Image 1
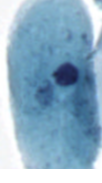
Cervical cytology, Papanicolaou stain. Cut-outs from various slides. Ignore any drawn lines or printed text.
Interpretation: superficial squamous cell(s).
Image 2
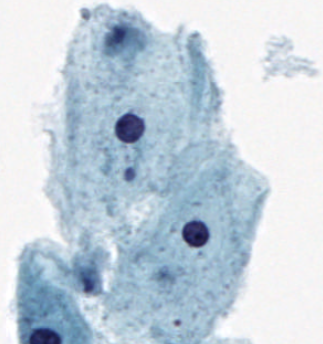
This shows Gardnerella vaginalis.
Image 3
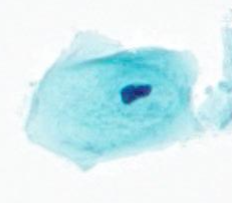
Seen here: superficial squamous cell(s) (category: normal cellular component).
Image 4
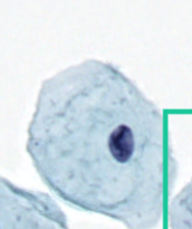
This shows intermediate squamous cell(s).